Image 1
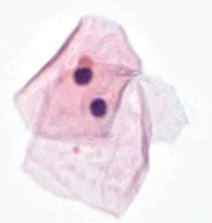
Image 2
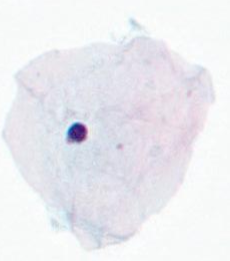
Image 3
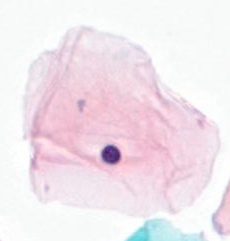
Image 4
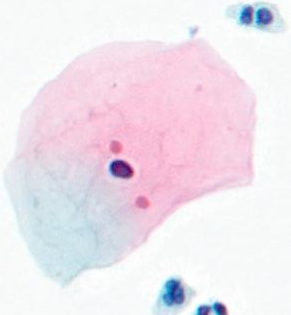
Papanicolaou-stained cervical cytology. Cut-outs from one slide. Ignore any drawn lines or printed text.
Image 1: superficial squamous cell(s)
Image 2: superficial squamous cell(s)
Image 3: superficial squamous cell(s)
Image 4: superficial squamous cell(s)